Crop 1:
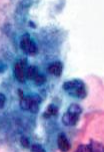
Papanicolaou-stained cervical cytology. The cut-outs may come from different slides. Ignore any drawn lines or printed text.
Finding: neutrophil(s)
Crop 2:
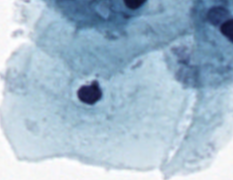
Finding: superficial squamous cell(s)
Category: normal cellular component
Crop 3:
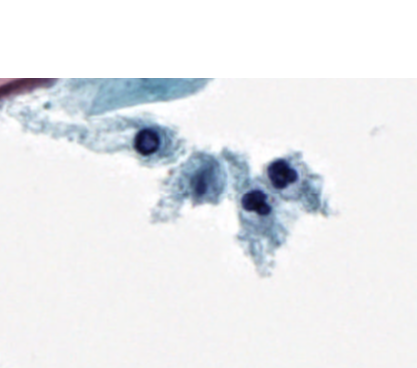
Finding: Trichomonas vaginalis
Category: organism
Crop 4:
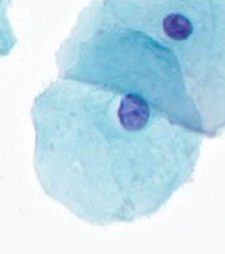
Finding: intermediate squamous cell(s)
Category: normal cellular component
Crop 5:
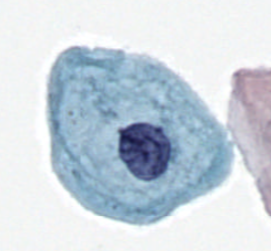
Finding: squamous metaplasia
Category: non-neoplastic finding
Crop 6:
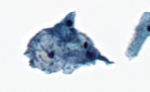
Finding: shift in flora suggestive of bacterial vaginosis
Category: organism
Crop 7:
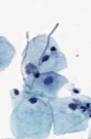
Finding: fungal organisms morphologically consistent with Candida spp.
Category: organism
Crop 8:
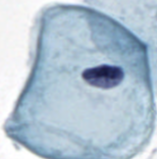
Finding: intermediate squamous cell(s)
Category: normal cellular component